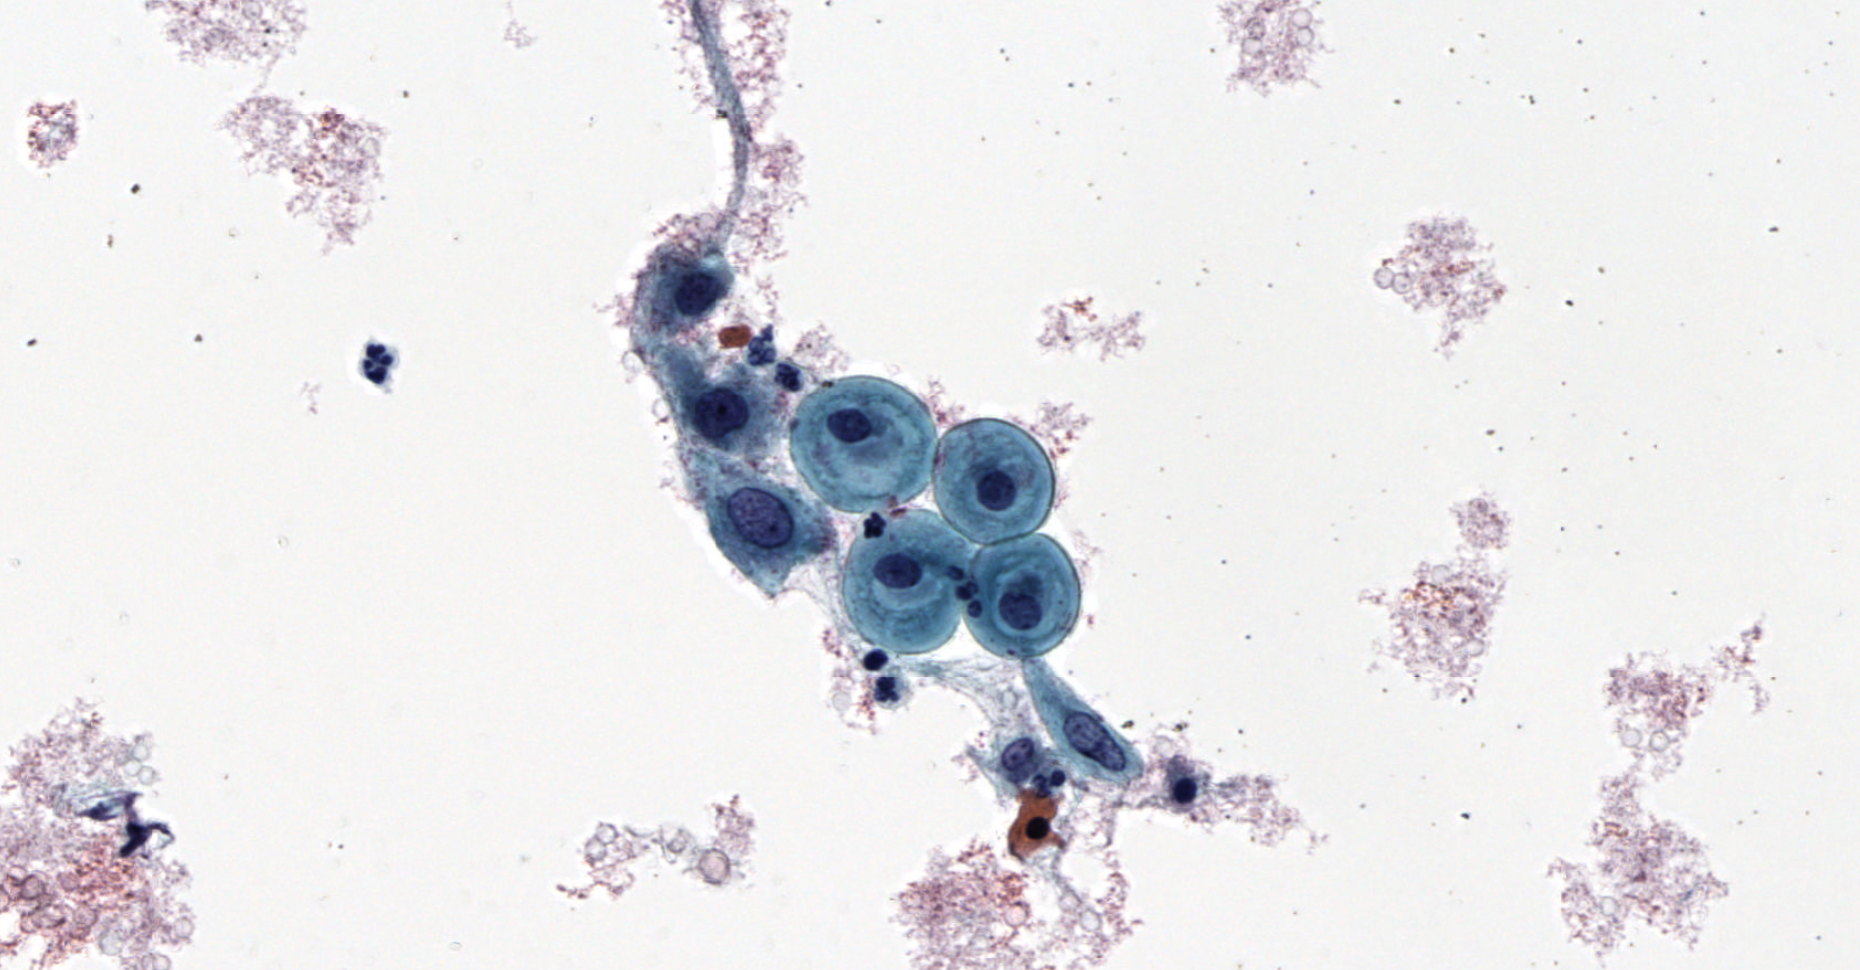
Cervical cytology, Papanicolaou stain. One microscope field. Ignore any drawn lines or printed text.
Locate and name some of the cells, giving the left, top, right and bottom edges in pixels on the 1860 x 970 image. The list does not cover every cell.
1. High-grade squamous intraepithelial lesion (HSIL): left=434, top=190, right=1430, bottom=832